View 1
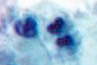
Gynecologic cytology (Pap test).
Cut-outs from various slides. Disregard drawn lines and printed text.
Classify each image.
Interpretation: neutrophil(s).
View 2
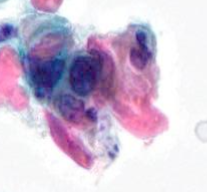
The finding here is squamous cell carcinoma.
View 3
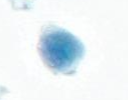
Seen here: Trichomonas vaginalis (category: organism).